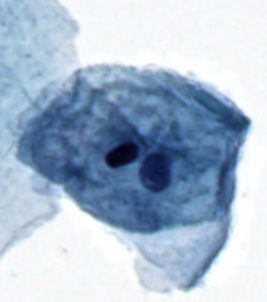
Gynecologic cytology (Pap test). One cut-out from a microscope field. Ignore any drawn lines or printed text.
{"finding": "intermediate squamous cell(s)", "category": "normal cellular component"}